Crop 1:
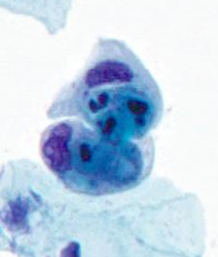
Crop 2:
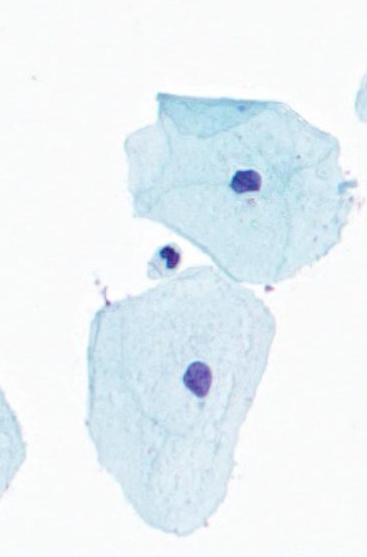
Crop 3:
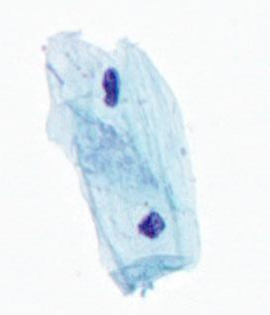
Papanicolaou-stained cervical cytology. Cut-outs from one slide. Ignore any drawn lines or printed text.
{"crop_1": "ASC-US", "crop_2": "intermediate squamous cell(s)", "crop_3": "intermediate squamous cell(s)"}